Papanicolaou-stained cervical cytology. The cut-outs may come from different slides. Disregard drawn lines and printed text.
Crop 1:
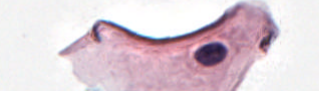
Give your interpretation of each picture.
Superficial squamous cell(s). Category: normal cellular component.
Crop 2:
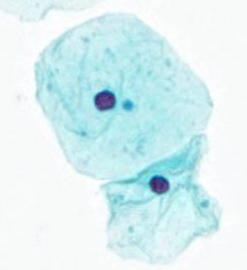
Read as superficial squamous cell(s).
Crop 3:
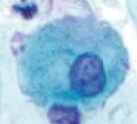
Interpretation: squamous metaplasia.
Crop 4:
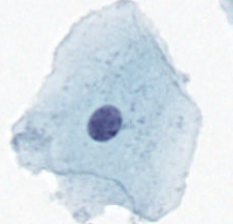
Interpretation: intermediate squamous cell(s).
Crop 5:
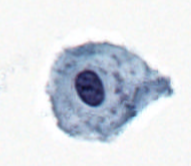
The finding here is intermediate squamous cell(s).